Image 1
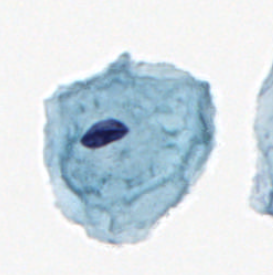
Pap test, light microscopy.
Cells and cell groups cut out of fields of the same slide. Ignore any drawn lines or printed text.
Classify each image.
Interpretation: intermediate squamous cell(s).
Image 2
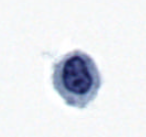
Seen here: squamous metaplasia (category: non-neoplastic finding).
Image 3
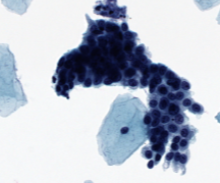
Endocervical glandular cell(s). Category: normal cellular component.